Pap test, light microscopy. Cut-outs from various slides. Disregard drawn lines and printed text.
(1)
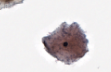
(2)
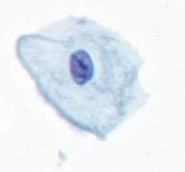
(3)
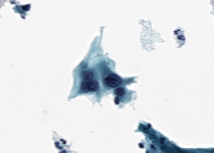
Image 1: superficial squamous cell(s)
Image 2: intermediate squamous cell(s)
Image 3: squamous metaplasia